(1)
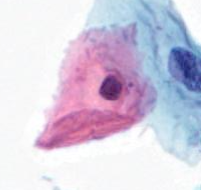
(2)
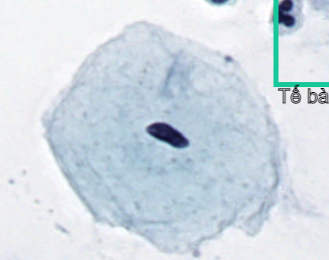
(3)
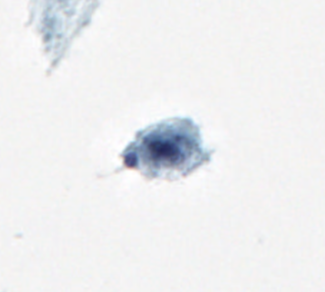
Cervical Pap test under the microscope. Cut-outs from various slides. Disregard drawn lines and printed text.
Image 1: atypical squamous cells of undetermined significance (ASC-US)
Image 2: superficial squamous cell(s)
Image 3: Trichomonas vaginalis